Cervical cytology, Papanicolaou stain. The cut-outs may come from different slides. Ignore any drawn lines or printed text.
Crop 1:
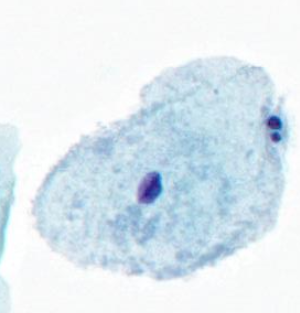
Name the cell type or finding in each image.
Read as intermediate squamous cell(s).
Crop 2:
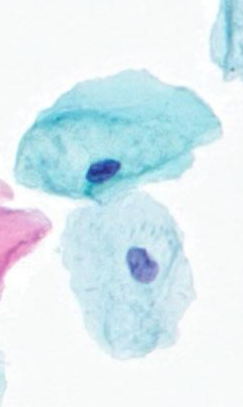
Intermediate squamous cell(s).
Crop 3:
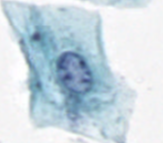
Intermediate squamous cell(s).
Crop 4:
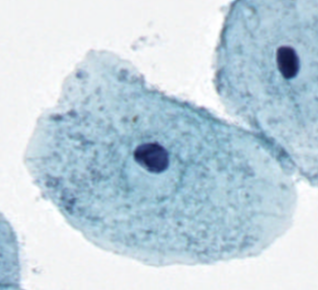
Interpretation: intermediate squamous cell(s).